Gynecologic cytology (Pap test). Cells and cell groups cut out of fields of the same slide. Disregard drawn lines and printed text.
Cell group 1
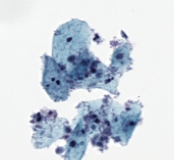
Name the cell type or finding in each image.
This shows Gardnerella vaginalis (shift in flora suggestive of bacterial vaginosis).
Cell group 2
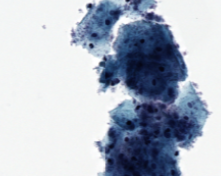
Seen here: Gardnerella vaginalis (shift in flora suggestive of bacterial vaginosis) (category: organism).
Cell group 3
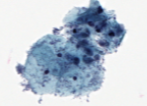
Gardnerella vaginalis (shift in flora suggestive of bacterial vaginosis). Category: organism.
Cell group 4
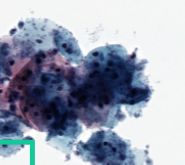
Gardnerella vaginalis (shift in flora suggestive of bacterial vaginosis). Category: organism.
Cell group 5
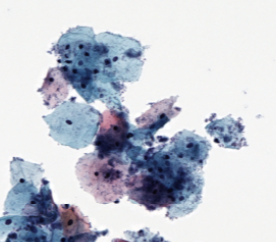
Interpretation: Gardnerella vaginalis (shift in flora suggestive of bacterial vaginosis).